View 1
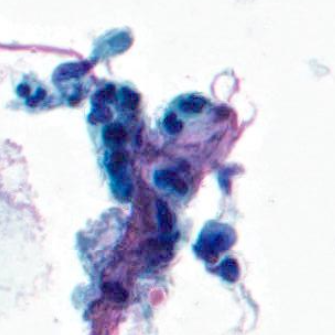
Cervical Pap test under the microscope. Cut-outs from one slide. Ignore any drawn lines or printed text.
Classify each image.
Interpretation: fungal organisms morphologically consistent with Candida spp.
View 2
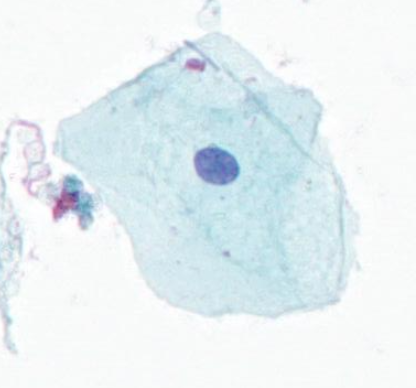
Seen here: intermediate squamous cell(s) (category: normal cellular component).
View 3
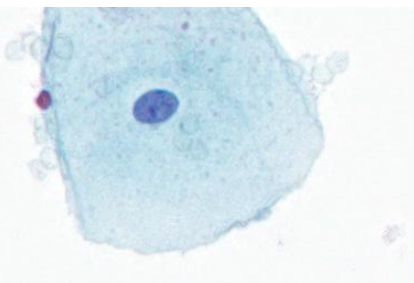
Intermediate squamous cell(s).
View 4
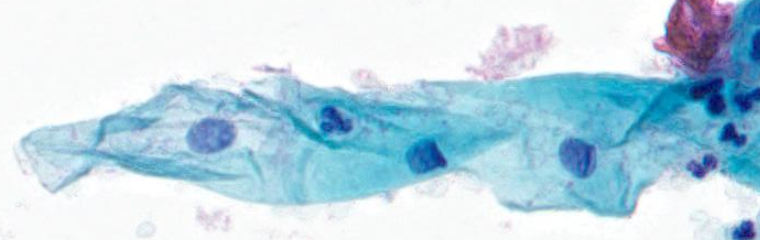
Intermediate squamous cell(s). Category: normal cellular component.
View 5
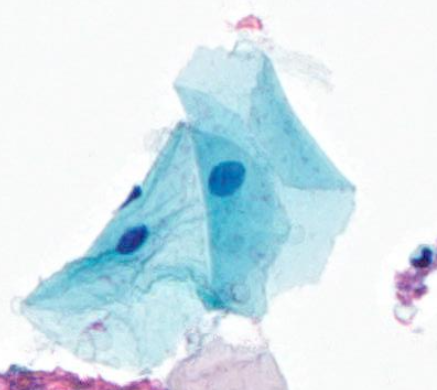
Intermediate squamous cell(s). Category: normal cellular component.
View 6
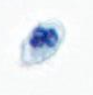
The finding here is polymorphonuclear neutrophil(s).